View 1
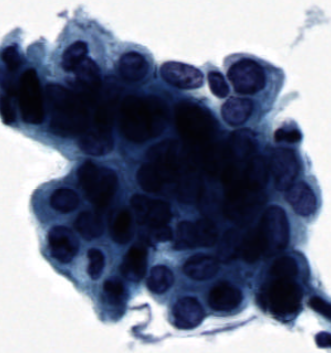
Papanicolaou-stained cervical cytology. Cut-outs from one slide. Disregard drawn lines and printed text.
HSIL. Category: epithelial cell abnormality, squamous.
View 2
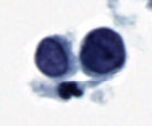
Seen here: HSIL (category: epithelial cell abnormality, squamous).
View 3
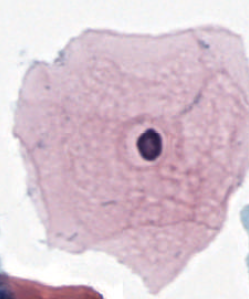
Interpretation: superficial squamous cell(s).
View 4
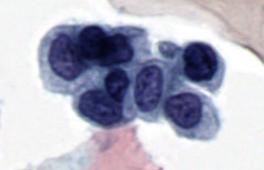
Interpretation: HSIL.